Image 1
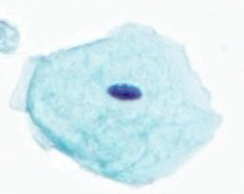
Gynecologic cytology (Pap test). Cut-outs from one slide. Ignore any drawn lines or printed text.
{"finding": "superficial squamous cell(s)", "category": "normal cellular component"}
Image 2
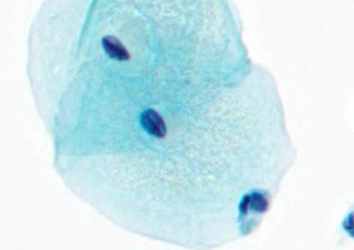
{"finding": "intermediate squamous cell(s)", "category": "normal cellular component"}
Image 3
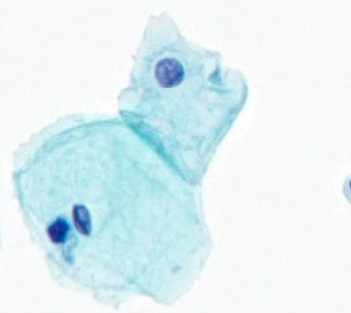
{"finding": "intermediate squamous cell(s)", "category": "normal cellular component"}
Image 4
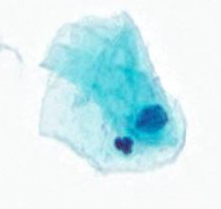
{"finding": "intermediate squamous cell(s)", "category": "normal cellular component"}
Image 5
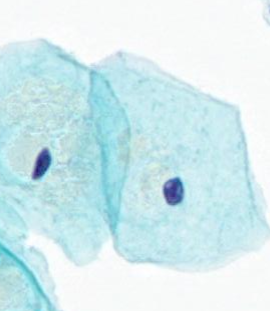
{"finding": "intermediate squamous cell(s)", "category": "normal cellular component"}
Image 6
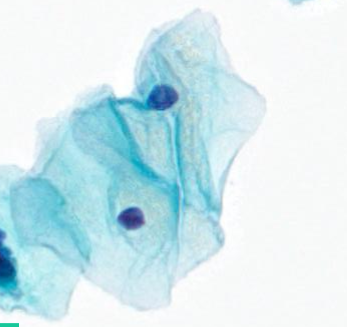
{"finding": "intermediate squamous cell(s)", "category": "normal cellular component"}
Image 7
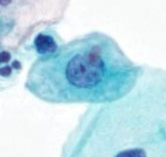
{"finding": "squamous metaplasia", "category": "non-neoplastic finding"}
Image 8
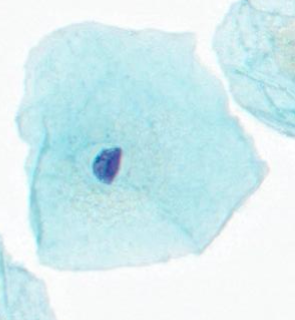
{"finding": "intermediate squamous cell(s)", "category": "normal cellular component"}